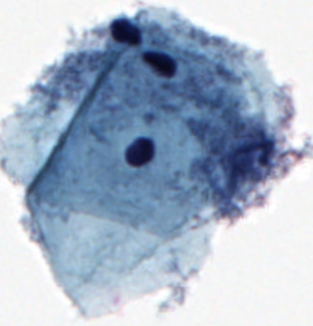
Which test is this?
Cervical cytology, Papanicolaou stain.
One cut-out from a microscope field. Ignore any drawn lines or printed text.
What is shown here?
Gardnerella vaginalis (shift in flora suggestive of bacterial vaginosis).